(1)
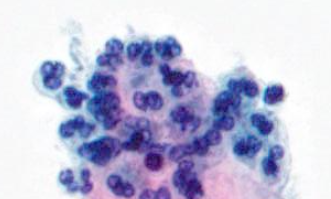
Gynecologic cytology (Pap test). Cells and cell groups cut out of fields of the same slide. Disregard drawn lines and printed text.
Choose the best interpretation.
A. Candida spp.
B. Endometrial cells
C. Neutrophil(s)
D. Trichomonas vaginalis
C. Neutrophil(s)
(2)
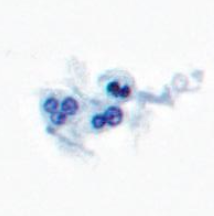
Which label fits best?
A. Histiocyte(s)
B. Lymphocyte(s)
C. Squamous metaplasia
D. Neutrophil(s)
D. Neutrophil(s)
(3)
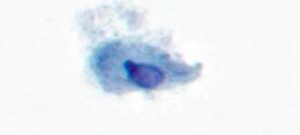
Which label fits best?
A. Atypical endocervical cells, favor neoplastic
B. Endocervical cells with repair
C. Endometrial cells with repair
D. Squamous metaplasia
D. Squamous metaplasia